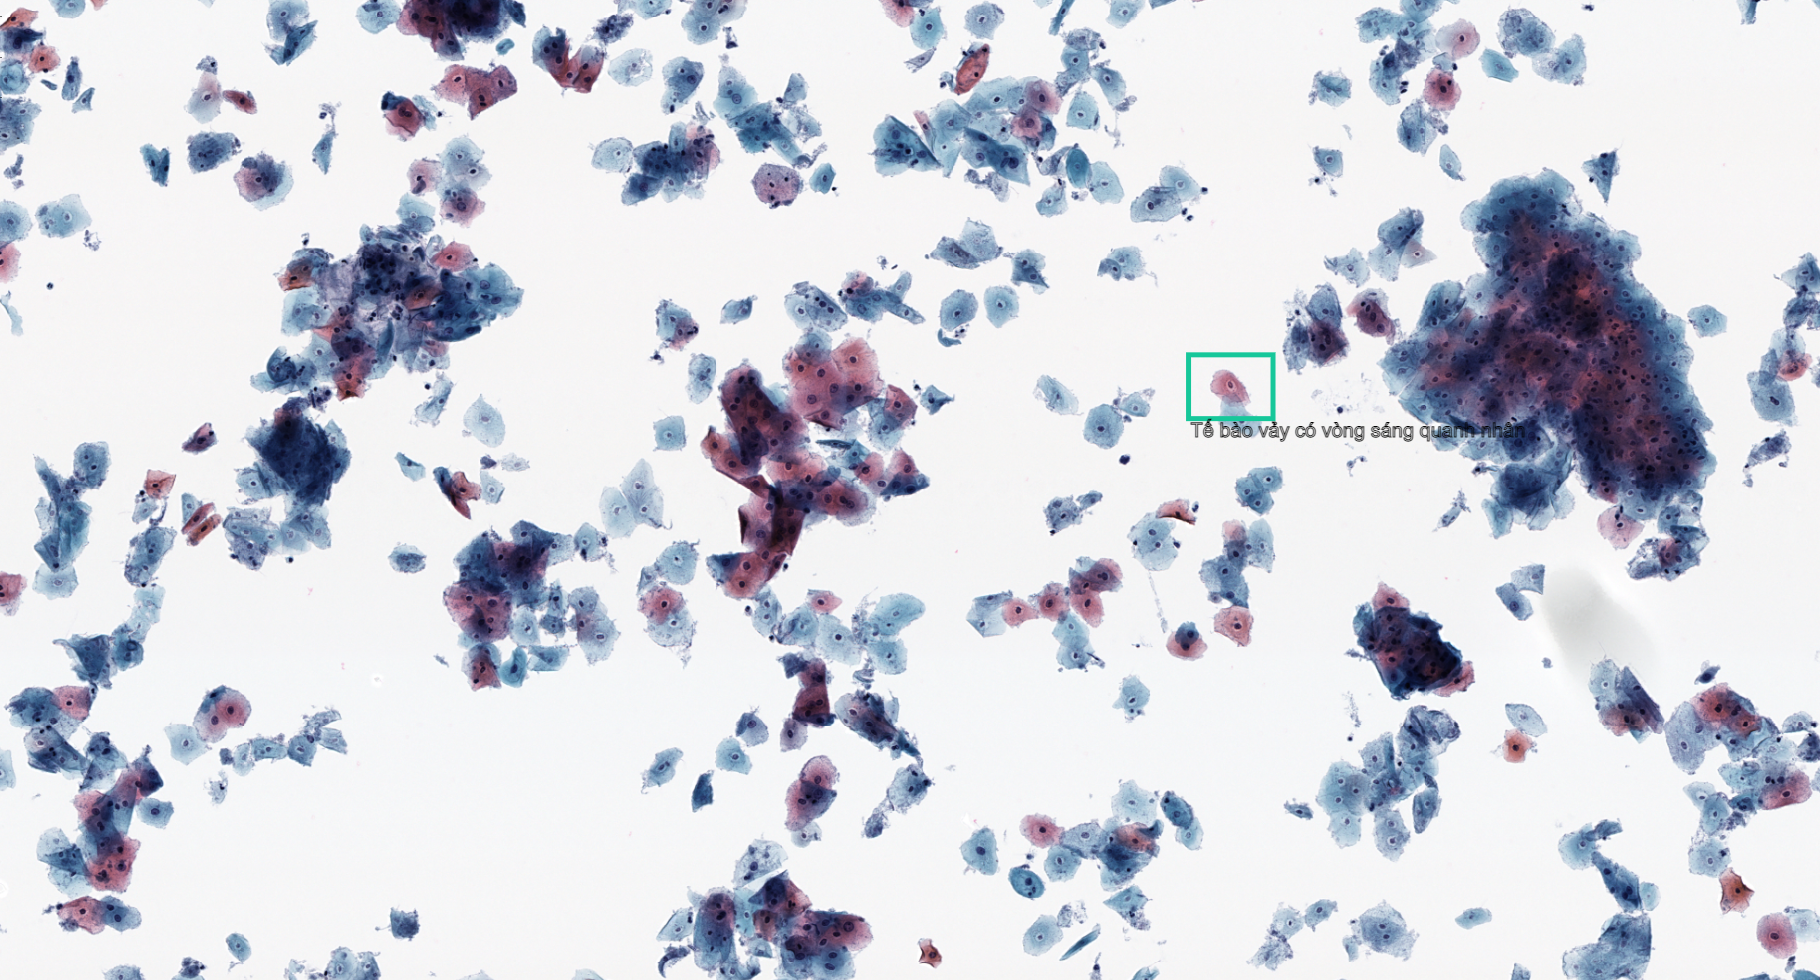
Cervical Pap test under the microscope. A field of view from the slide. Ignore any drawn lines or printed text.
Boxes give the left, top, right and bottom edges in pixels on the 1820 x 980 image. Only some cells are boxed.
1. Squamous cell(s) with a perinuclear halo: left=468, top=465, right=519, bottom=515
2. Squamous cell(s) with a perinuclear halo: left=1189, top=355, right=1273, bottom=419
3. Squamous cell(s) with a perinuclear halo: left=1283, top=121, right=1372, bottom=197